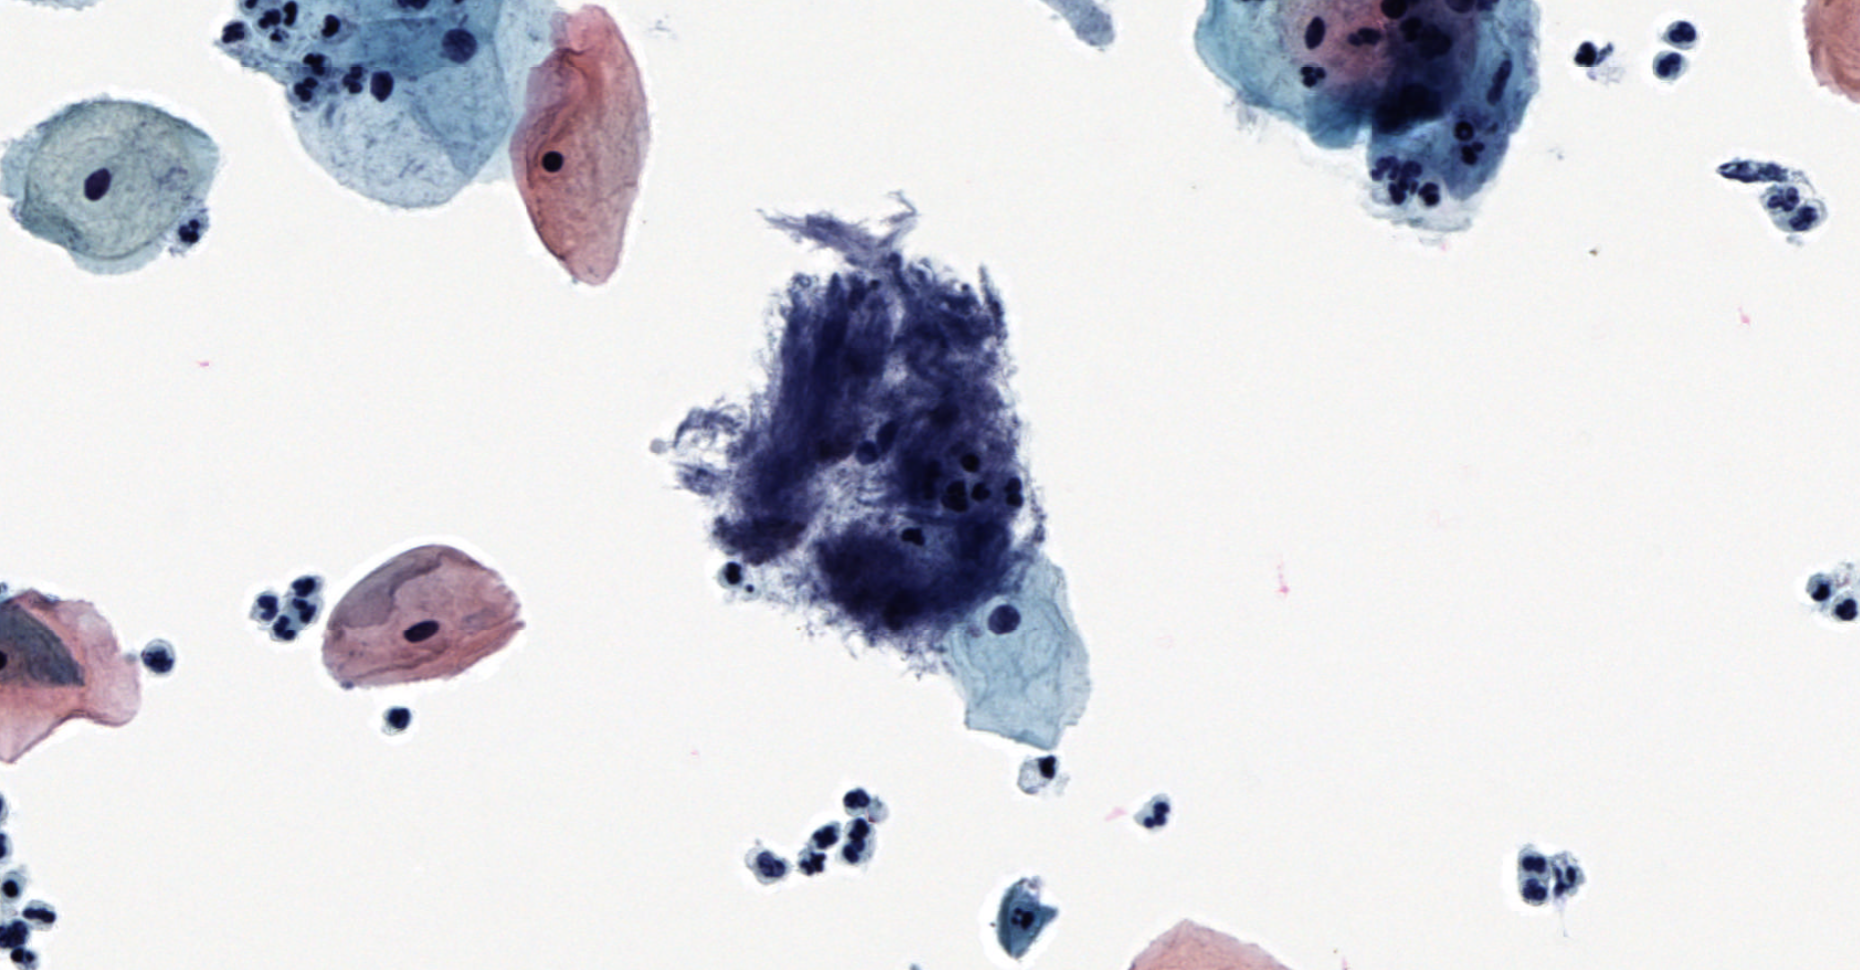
Cervical cytology, Papanicolaou stain.
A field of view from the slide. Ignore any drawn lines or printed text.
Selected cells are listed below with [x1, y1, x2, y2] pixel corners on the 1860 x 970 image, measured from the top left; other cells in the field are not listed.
Intermediate squamous cell(s) at [0, 71, 240, 320]
Intermediate squamous cell(s) at [218, 0, 522, 217]
Superficial squamous cell(s) at [472, 0, 695, 298]
Bacteria morphologically consistent with Actinomyces spp. at [625, 235, 1136, 692]